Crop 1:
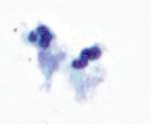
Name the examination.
Papanicolaou-stained cervical cytology.
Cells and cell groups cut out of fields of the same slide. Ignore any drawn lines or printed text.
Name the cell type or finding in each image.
This shows neutrophil(s).
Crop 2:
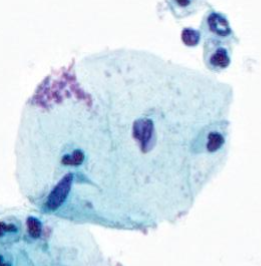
This shows intermediate squamous cell(s).
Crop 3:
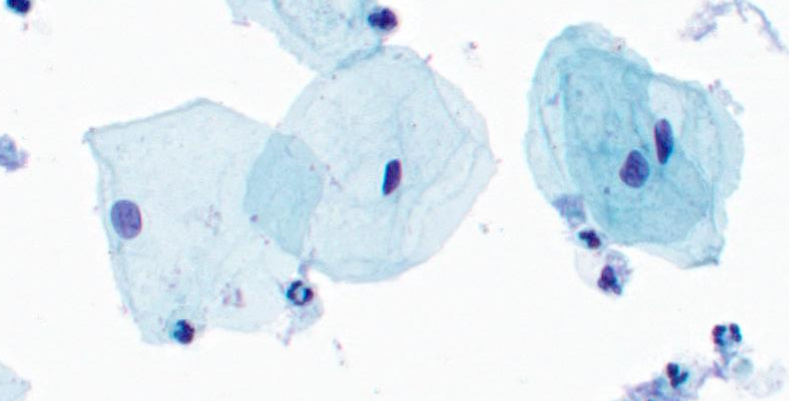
Interpretation: intermediate squamous cell(s).
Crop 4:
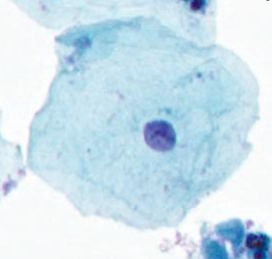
The finding here is intermediate squamous cell(s).